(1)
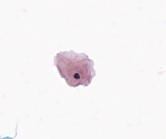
Cervical cytology, Papanicolaou stain.
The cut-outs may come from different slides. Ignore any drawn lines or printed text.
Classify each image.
Read as superficial squamous cell(s).
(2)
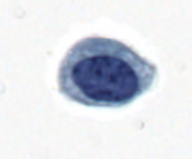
Atypical squamous cells, cannot exclude HSIL (ASC-H).
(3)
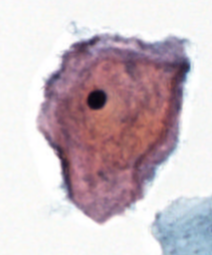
Seen here: superficial squamous cell(s) (category: normal cellular component).
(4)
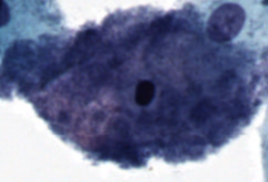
This shows Gardnerella vaginalis.
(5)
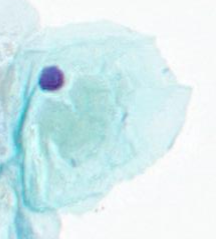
Read as superficial squamous cell(s).
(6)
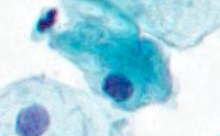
Read as intermediate squamous cell(s).